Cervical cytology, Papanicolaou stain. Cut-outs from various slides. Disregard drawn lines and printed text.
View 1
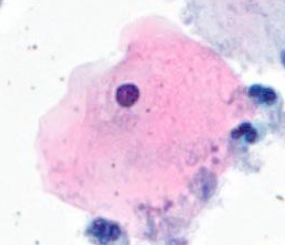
Interpretation: superficial squamous cell(s).
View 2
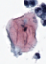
Seen here: superficial squamous cell(s) (category: normal cellular component).
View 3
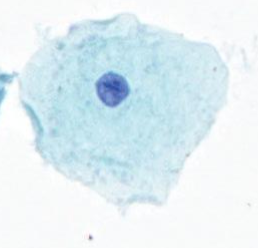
Seen here: intermediate squamous cell(s) (category: normal cellular component).
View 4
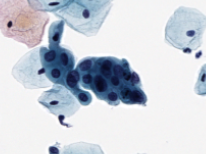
Seen here: squamous metaplasia (category: non-neoplastic finding).
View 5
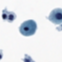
This shows squamous metaplasia.